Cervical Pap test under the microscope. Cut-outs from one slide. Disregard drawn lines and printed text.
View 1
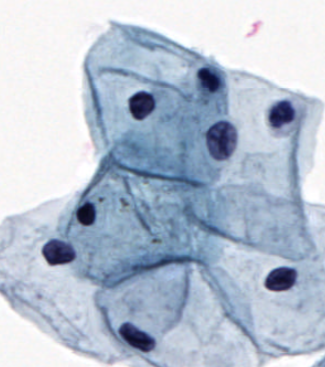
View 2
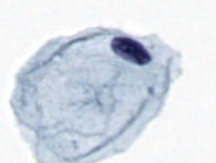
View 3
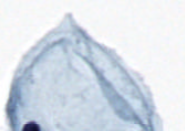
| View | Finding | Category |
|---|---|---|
| 1 | intermediate squamous cell(s) | normal cellular component |
| 2 | intermediate squamous cell(s) | normal cellular component |
| 3 | superficial squamous cell(s) | normal cellular component |